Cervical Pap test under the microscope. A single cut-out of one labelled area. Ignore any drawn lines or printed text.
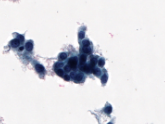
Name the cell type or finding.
Seen here: squamous cell carcinoma (category: epithelial cell abnormality, squamous).